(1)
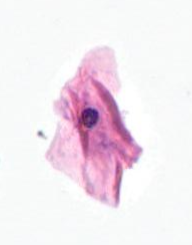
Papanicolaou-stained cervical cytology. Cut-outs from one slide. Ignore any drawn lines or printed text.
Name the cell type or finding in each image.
This shows superficial squamous cell(s).
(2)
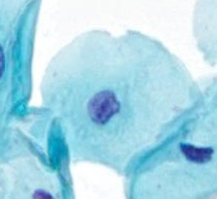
The finding here is intermediate squamous cell(s).
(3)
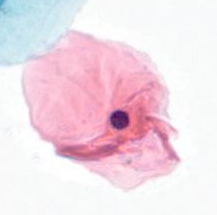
This shows superficial squamous cell(s).